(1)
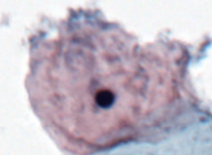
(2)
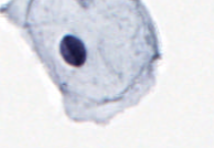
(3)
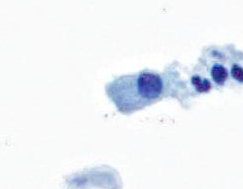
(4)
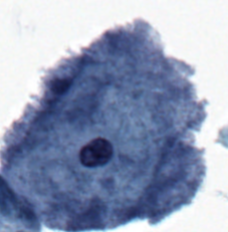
Papanicolaou-stained cervical cytology.
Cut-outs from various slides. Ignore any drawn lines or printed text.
Image 1: superficial squamous cell(s)
Image 2: intermediate squamous cell(s)
Image 3: endocervical cell(s)
Image 4: Gardnerella vaginalis